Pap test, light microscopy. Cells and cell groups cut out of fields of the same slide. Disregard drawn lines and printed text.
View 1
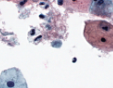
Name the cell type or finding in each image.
Read as Trichomonas vaginalis.
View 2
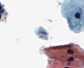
The finding here is Trichomonas vaginalis.
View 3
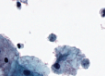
Seen here: Trichomonas vaginalis (category: organism).
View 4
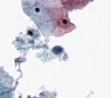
The finding here is Trichomonas vaginalis.